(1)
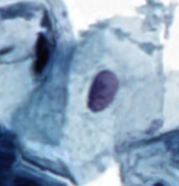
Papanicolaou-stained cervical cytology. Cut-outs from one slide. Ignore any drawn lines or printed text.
Intermediate squamous cell(s).
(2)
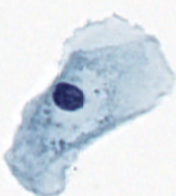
Intermediate squamous cell(s). Category: normal cellular component.
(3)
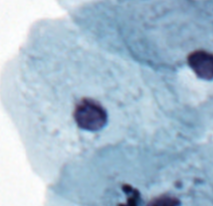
The finding here is intermediate squamous cell(s).
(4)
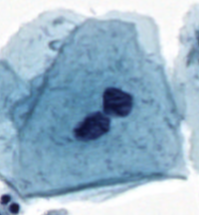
This shows intermediate squamous cell(s).
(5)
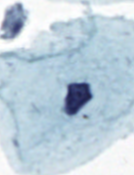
The finding here is superficial squamous cell(s).
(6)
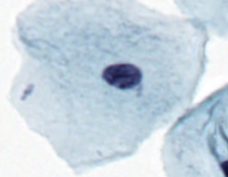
Read as intermediate squamous cell(s).